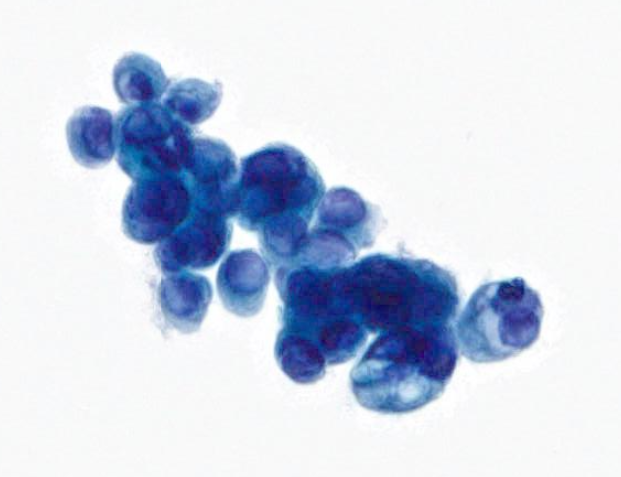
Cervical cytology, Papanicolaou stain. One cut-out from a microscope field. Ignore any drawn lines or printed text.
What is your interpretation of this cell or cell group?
Seen here: cell(s) infected with herpes simplex virus (HSV) (category: organism).